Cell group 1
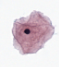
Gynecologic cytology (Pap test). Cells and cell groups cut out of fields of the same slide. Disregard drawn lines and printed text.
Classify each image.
Interpretation: superficial squamous cell(s).
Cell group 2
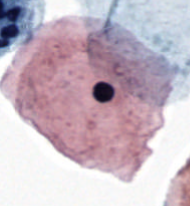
Superficial squamous cell(s). Category: normal cellular component.
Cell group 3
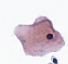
Read as superficial squamous cell(s).
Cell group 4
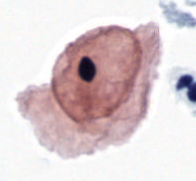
Seen here: superficial squamous cell(s) (category: normal cellular component).
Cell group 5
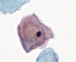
The finding here is superficial squamous cell(s).
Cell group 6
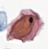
This shows superficial squamous cell(s).
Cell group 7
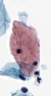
Interpretation: superficial squamous cell(s).
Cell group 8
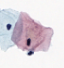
Superficial squamous cell(s). Category: normal cellular component.